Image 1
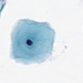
Papanicolaou-stained cervical cytology.
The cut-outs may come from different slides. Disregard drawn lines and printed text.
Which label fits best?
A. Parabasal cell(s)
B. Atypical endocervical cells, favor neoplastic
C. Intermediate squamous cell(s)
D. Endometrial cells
C. Intermediate squamous cell(s)
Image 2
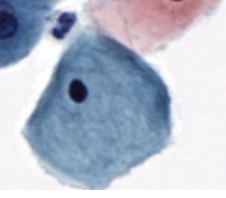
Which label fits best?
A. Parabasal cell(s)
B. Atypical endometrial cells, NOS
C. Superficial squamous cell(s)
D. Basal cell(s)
C. Superficial squamous cell(s)
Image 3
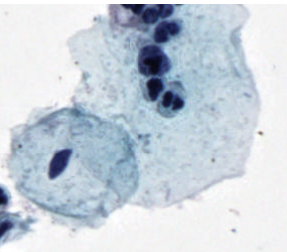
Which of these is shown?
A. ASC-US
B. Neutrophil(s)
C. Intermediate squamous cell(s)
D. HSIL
C. Intermediate squamous cell(s)